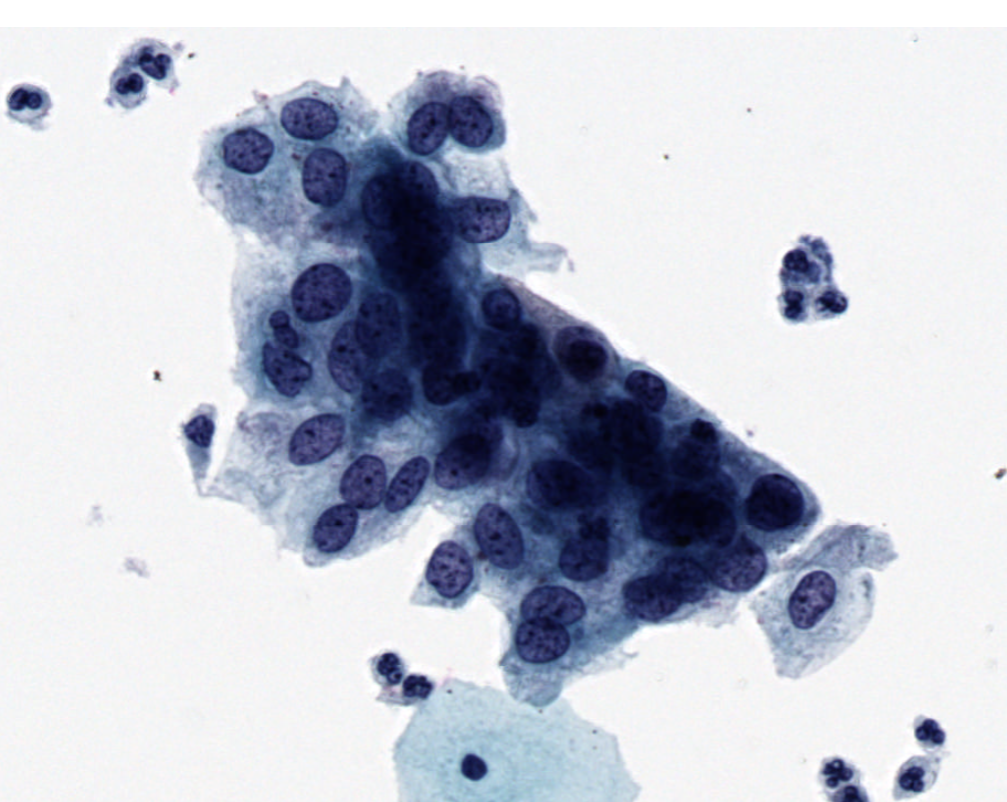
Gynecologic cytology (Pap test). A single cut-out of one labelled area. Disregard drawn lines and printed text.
Interpretation: ASC-H.